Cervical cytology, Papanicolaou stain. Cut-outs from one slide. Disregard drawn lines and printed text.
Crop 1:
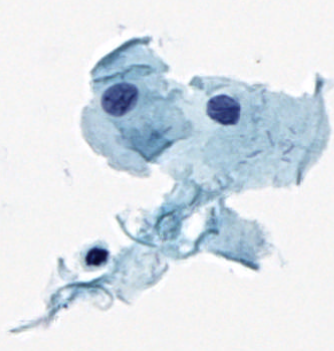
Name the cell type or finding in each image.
Intermediate squamous cell(s).
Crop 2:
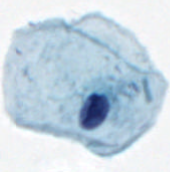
Intermediate squamous cell(s). Category: normal cellular component.
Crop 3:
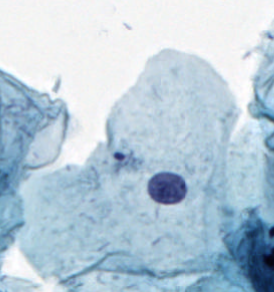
Seen here: intermediate squamous cell(s) (category: normal cellular component).
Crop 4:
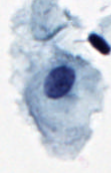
Seen here: atypical squamous cells of undetermined significance (ASC-US) (category: epithelial cell abnormality, squamous).
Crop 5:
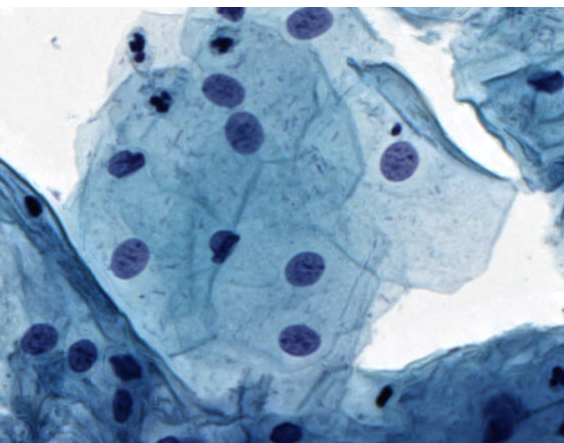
Seen here: intermediate squamous cell(s) (category: normal cellular component).